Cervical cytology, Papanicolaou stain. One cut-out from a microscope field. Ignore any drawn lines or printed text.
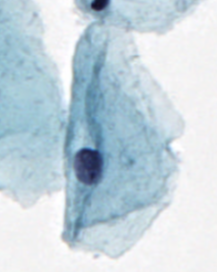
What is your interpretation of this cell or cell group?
Intermediate squamous cell(s). Category: normal cellular component.